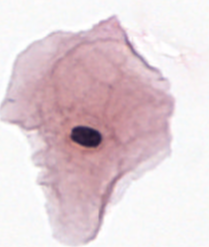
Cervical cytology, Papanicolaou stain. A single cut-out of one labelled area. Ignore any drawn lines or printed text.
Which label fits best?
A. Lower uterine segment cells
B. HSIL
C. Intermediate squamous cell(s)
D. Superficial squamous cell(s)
D. Superficial squamous cell(s)